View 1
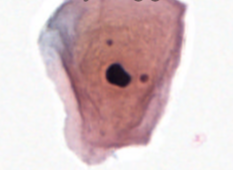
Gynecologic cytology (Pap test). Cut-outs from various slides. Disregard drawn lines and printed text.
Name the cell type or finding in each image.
Superficial squamous cell(s). Category: normal cellular component.
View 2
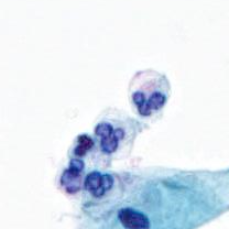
Neutrophil(s).
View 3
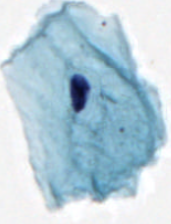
Read as intermediate squamous cell(s).
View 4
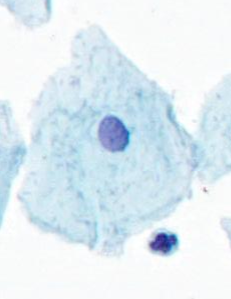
Seen here: intermediate squamous cell(s) (category: normal cellular component).
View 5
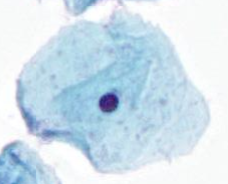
Read as superficial squamous cell(s).
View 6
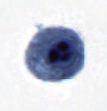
Parabasal cell(s).
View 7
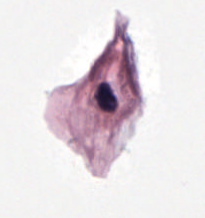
Superficial squamous cell(s). Category: normal cellular component.
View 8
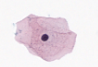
Read as superficial squamous cell(s).